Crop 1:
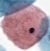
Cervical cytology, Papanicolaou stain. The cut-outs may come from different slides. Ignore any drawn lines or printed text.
Seen here: superficial squamous cell(s) (category: normal cellular component).
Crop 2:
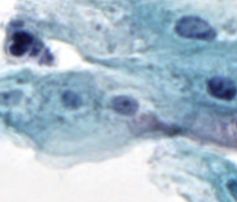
Trichomonas vaginalis. Category: organism.